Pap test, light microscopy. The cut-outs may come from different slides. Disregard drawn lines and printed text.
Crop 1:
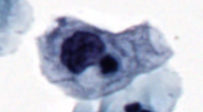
The finding here is LSIL.
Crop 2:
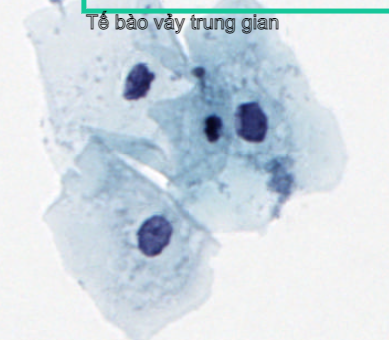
The finding here is intermediate squamous cell(s).
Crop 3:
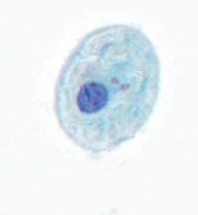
Read as intermediate squamous cell(s).
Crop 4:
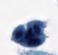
Read as ASC-US.
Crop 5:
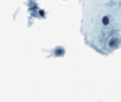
Trichomonas vaginalis. Category: organism.